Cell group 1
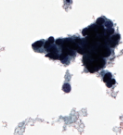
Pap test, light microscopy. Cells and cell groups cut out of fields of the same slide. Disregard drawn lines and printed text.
This shows HSIL.
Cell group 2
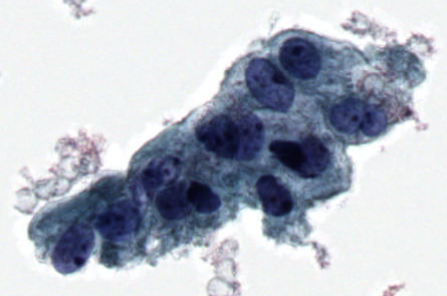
HSIL.
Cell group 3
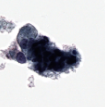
This shows HSIL.
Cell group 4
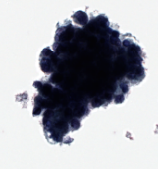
Seen here: HSIL (category: epithelial cell abnormality, squamous).
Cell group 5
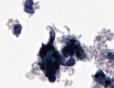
HSIL.
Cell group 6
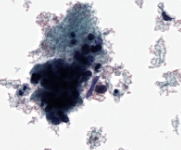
This shows HSIL.
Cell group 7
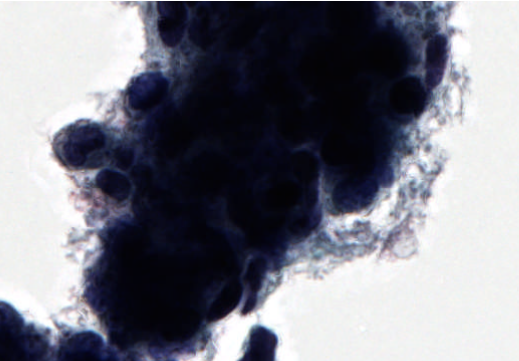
The finding here is HSIL.
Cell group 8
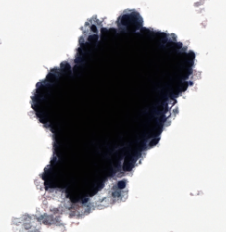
HSIL. Category: epithelial cell abnormality, squamous.